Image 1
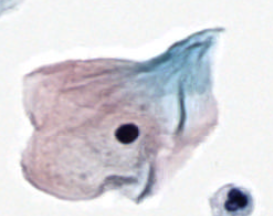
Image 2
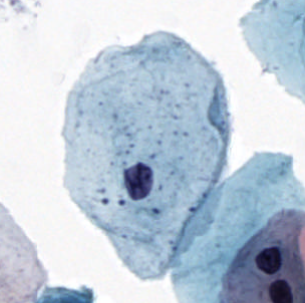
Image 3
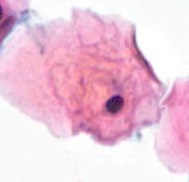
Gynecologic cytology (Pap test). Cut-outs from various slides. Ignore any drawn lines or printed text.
Image 1: superficial squamous cell(s)
Image 2: intermediate squamous cell(s)
Image 3: superficial squamous cell(s)